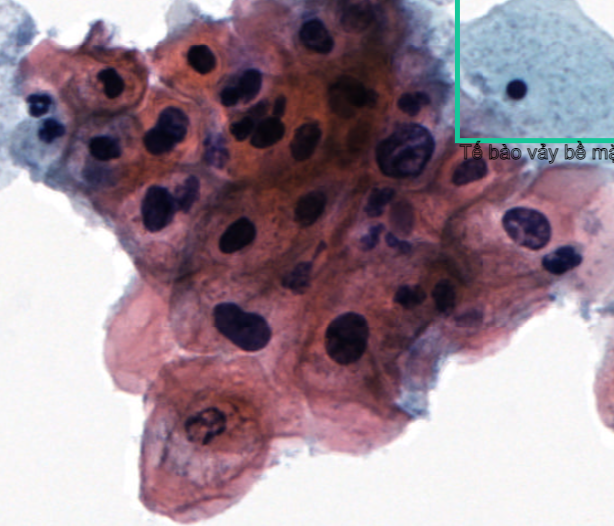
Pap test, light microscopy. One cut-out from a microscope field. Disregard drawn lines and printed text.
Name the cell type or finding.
The finding here is LSIL.